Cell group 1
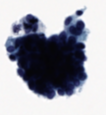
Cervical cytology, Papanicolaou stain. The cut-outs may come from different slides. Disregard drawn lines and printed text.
{"finding": "ASC-H", "category": "epithelial cell abnormality, squamous"}
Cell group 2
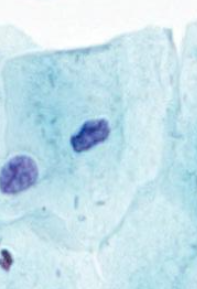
{"finding": "superficial squamous cell(s)", "category": "normal cellular component"}